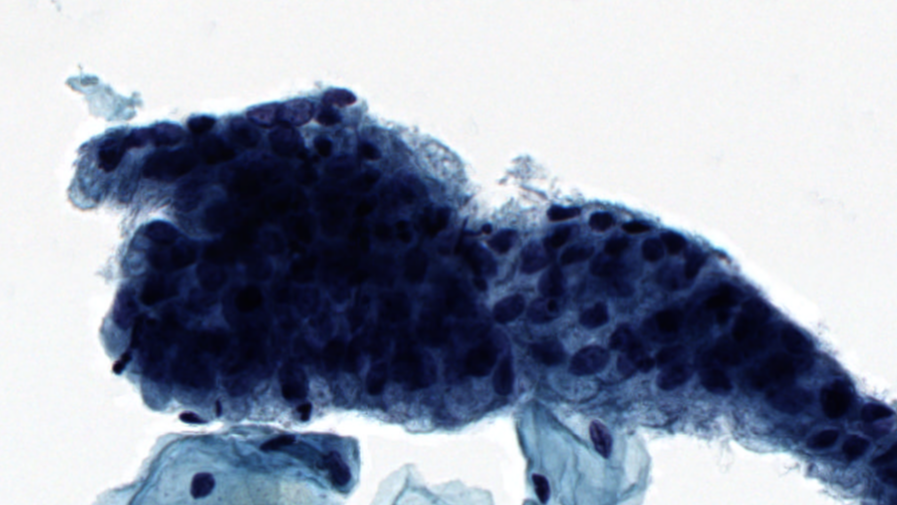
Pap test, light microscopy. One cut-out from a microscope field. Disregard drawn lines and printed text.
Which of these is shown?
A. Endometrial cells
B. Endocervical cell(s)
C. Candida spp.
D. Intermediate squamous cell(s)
B. Endocervical cell(s)